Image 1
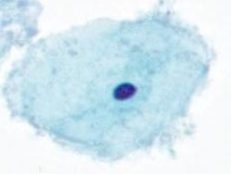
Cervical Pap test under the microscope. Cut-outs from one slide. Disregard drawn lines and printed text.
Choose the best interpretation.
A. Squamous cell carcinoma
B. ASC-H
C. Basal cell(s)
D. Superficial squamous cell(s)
D. Superficial squamous cell(s)
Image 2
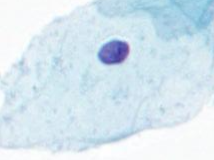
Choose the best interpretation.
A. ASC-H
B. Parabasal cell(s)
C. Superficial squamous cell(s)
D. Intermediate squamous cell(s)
D. Intermediate squamous cell(s)